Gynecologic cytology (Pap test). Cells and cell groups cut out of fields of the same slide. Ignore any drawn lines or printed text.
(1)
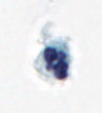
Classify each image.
Neutrophil(s).
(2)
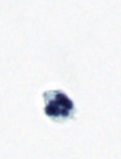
Neutrophil(s).